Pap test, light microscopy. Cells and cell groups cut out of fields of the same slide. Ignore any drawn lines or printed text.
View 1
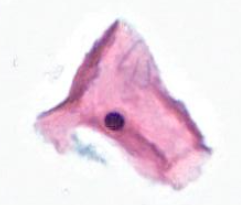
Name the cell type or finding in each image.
Superficial squamous cell(s).
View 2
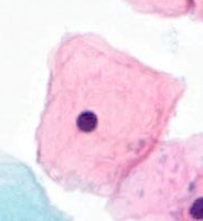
Read as superficial squamous cell(s).
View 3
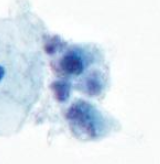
Trichomonas vaginalis. Category: organism.
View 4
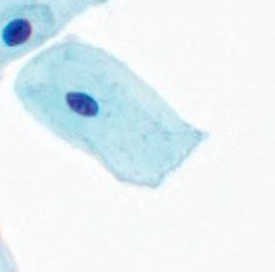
Seen here: intermediate squamous cell(s) (category: normal cellular component).
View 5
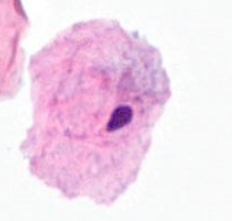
Superficial squamous cell(s). Category: normal cellular component.